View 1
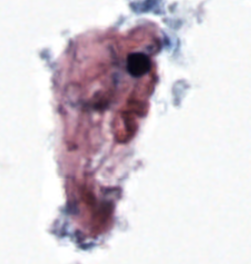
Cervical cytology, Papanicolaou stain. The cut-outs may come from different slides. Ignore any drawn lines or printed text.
{"finding": "superficial squamous cell(s)", "category": "normal cellular component"}
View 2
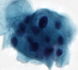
{"finding": "LSIL", "category": "epithelial cell abnormality, squamous"}
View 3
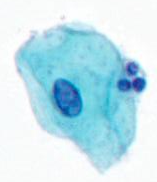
{"finding": "intermediate squamous cell(s)", "category": "normal cellular component"}
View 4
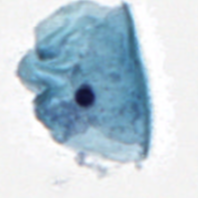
{"finding": "superficial squamous cell(s)", "category": "normal cellular component"}